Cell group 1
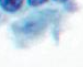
Papanicolaou-stained cervical cytology.
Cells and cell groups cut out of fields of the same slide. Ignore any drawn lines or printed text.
{"finding": "Trichomonas vaginalis", "category": "organism"}
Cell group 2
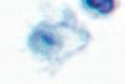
{"finding": "Trichomonas vaginalis", "category": "organism"}
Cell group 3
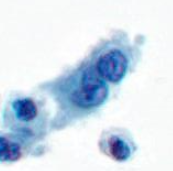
{"finding": "squamous metaplasia", "category": "non-neoplastic finding"}
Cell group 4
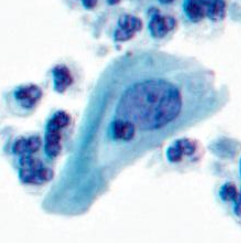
{"finding": "squamous metaplasia", "category": "non-neoplastic finding"}